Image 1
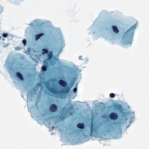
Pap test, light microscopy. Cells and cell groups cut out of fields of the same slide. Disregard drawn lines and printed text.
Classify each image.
This shows intermediate squamous cell(s).
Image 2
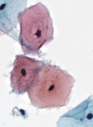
This shows superficial squamous cell(s).
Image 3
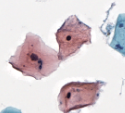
Read as superficial squamous cell(s).
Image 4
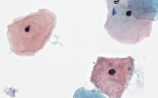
Superficial squamous cell(s). Category: normal cellular component.
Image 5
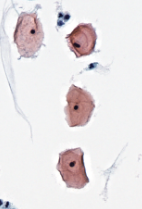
Superficial squamous cell(s). Category: normal cellular component.
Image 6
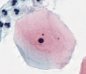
Read as superficial squamous cell(s).